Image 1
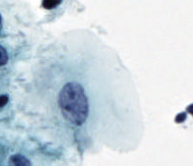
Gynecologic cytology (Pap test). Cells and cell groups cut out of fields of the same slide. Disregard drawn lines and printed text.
{"finding": "intermediate squamous cell(s)", "category": "normal cellular component"}
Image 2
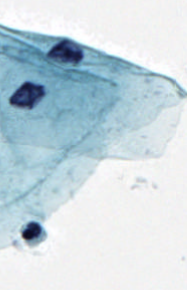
{"finding": "intermediate squamous cell(s)", "category": "normal cellular component"}